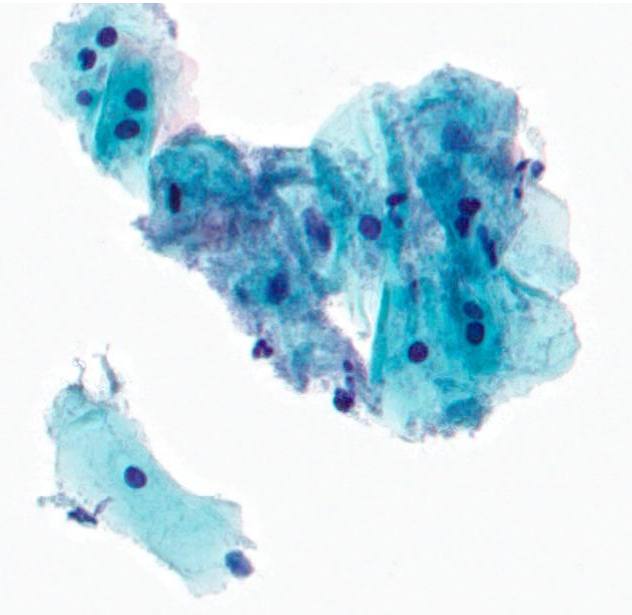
Pap test, light microscopy.
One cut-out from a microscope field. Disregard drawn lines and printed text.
This shows shift in flora suggestive of bacterial vaginosis.